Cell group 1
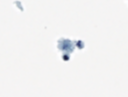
Gynecologic cytology (Pap test).
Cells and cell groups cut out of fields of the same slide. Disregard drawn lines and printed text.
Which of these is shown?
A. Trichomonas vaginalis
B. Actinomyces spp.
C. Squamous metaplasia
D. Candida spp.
A. Trichomonas vaginalis
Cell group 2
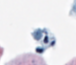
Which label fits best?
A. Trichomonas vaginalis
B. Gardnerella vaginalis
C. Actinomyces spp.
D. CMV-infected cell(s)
A. Trichomonas vaginalis
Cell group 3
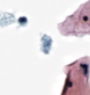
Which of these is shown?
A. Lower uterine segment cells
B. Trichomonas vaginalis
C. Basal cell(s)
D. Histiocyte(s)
B. Trichomonas vaginalis